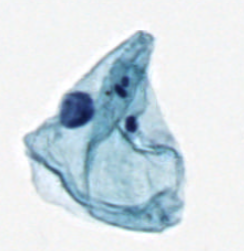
Papanicolaou-stained cervical cytology.
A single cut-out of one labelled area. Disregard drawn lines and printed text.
Read as intermediate squamous cell(s).